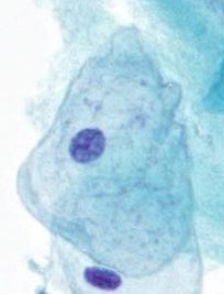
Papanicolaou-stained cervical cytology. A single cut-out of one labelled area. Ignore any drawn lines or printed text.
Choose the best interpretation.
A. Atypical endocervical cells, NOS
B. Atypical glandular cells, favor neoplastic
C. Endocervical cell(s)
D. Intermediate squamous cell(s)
D. Intermediate squamous cell(s)